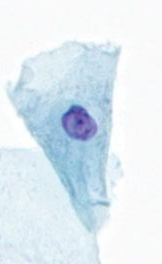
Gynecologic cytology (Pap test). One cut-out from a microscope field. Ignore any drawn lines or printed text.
Read as intermediate squamous cell(s).